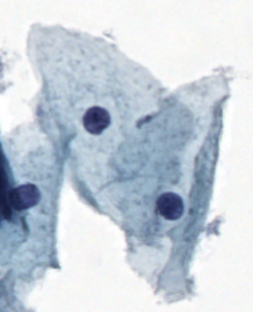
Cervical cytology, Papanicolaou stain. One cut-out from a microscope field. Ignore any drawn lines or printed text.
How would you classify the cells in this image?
Interpretation: intermediate squamous cell(s).